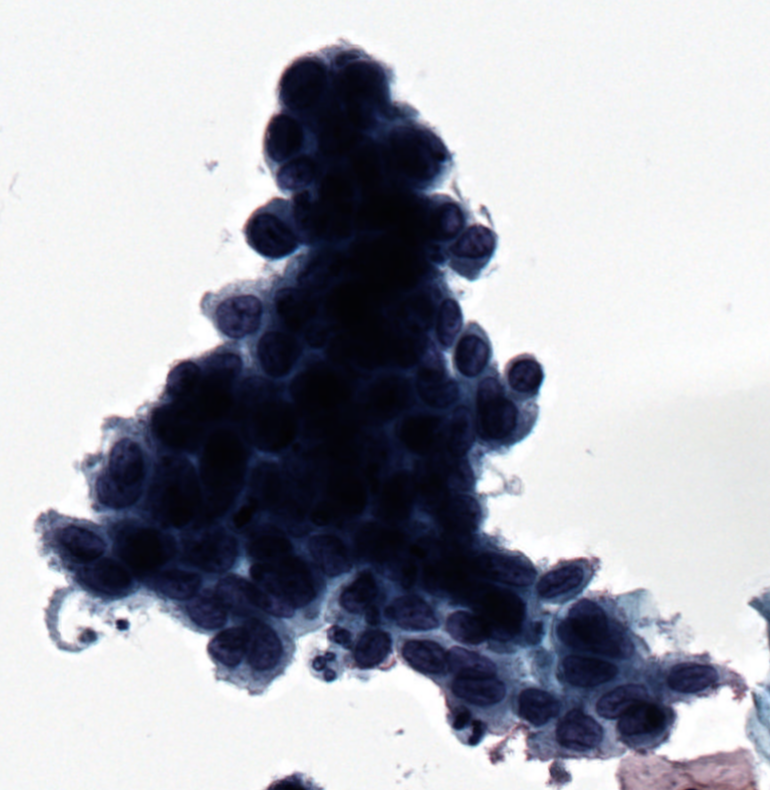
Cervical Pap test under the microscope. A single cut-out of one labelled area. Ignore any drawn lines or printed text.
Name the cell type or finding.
Endocervical cell(s).